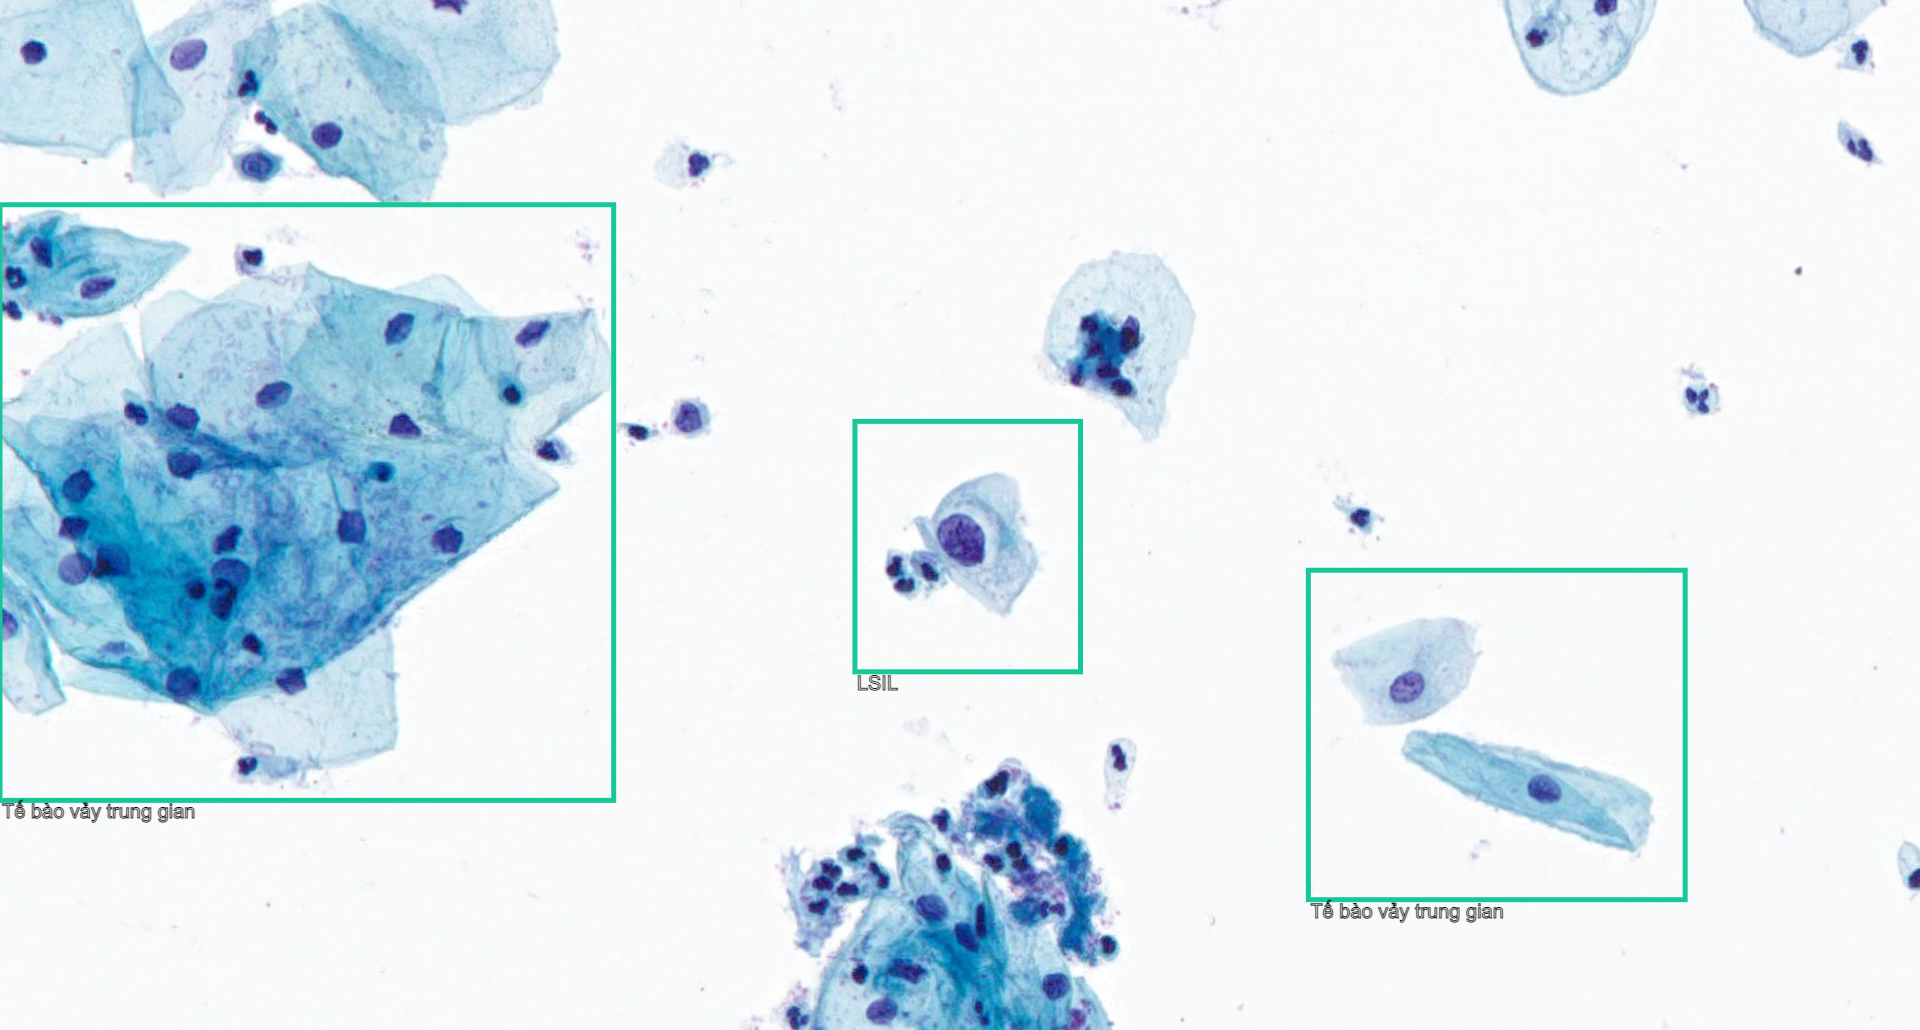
Papanicolaou-stained cervical cytology.
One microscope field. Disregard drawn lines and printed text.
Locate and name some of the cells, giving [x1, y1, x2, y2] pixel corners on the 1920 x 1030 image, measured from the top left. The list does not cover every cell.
1. Intermediate squamous cell(s): [0, 205, 614, 800]
2. LSIL: [855, 421, 1081, 672]
3. Intermediate squamous cell(s): [1308, 570, 1685, 900]